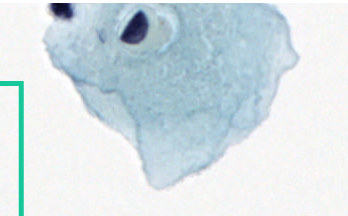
Cervical cytology, Papanicolaou stain.
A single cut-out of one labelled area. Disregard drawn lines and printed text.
Seen here: intermediate squamous cell(s) (category: normal cellular component).